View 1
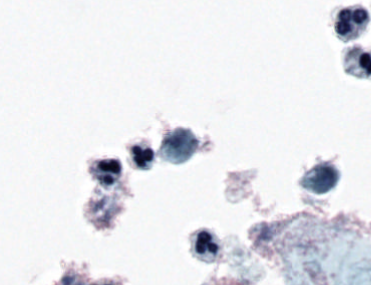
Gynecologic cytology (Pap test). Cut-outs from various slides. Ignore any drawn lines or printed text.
The finding here is Trichomonas vaginalis.
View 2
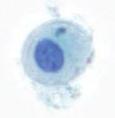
Seen here: parabasal cell(s) (category: normal cellular component).
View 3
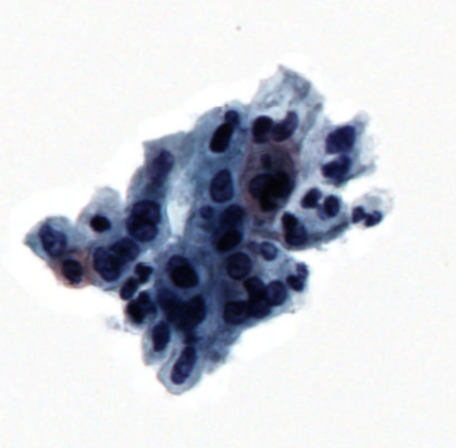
Interpretation: HSIL.
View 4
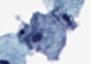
Gardnerella vaginalis (shift in flora suggestive of bacterial vaginosis). Category: organism.